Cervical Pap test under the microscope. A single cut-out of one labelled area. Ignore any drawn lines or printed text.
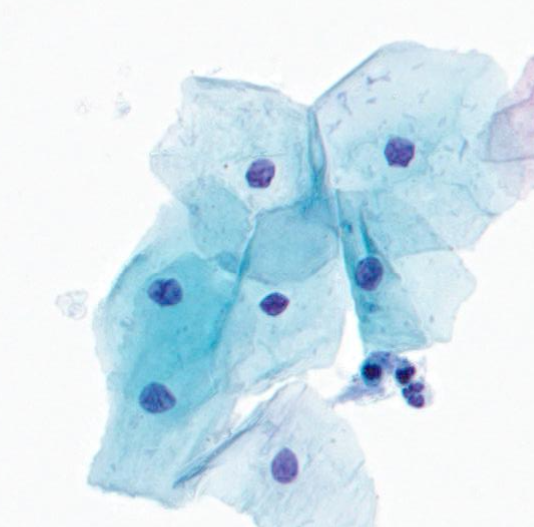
Interpretation: intermediate squamous cell(s).